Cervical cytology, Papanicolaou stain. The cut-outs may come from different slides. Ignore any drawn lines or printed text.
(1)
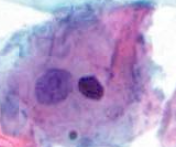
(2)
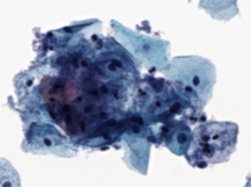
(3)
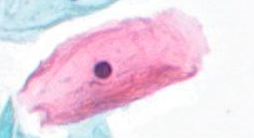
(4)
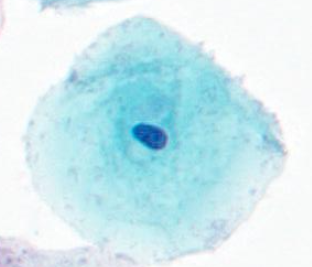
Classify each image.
Image 1: superficial squamous cell(s)
Image 2: Gardnerella vaginalis
Image 3: superficial squamous cell(s)
Image 4: intermediate squamous cell(s)